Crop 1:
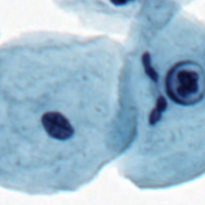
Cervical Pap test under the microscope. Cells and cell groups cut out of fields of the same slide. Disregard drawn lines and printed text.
The finding here is intermediate squamous cell(s).
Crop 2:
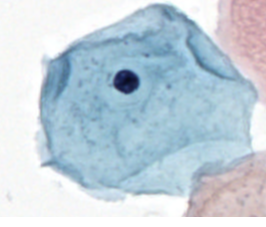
Interpretation: intermediate squamous cell(s).
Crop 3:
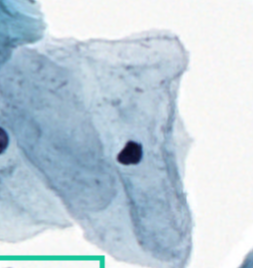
This shows intermediate squamous cell(s).
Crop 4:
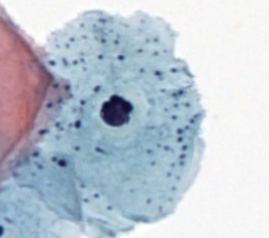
Interpretation: intermediate squamous cell(s).
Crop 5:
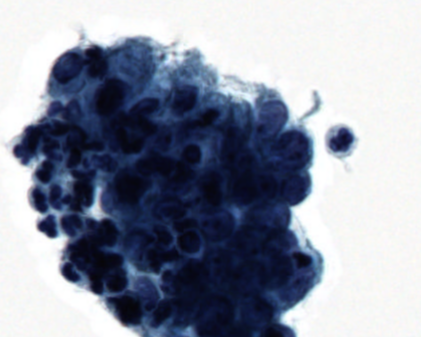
Read as atypical glandular cells, favor neoplastic (AGC-FN).
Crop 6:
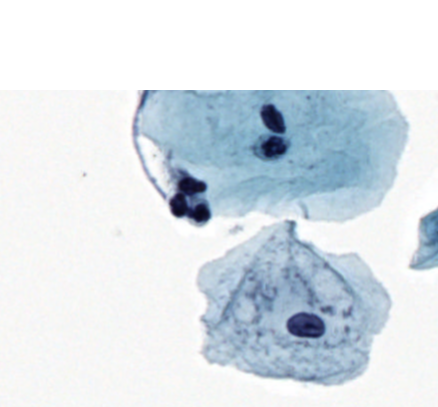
Interpretation: intermediate squamous cell(s).
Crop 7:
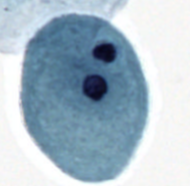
Seen here: squamous metaplasia (category: non-neoplastic finding).
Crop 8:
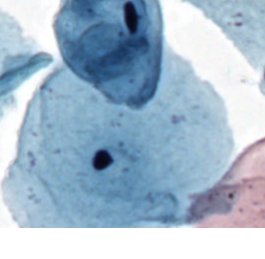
Superficial squamous cell(s).